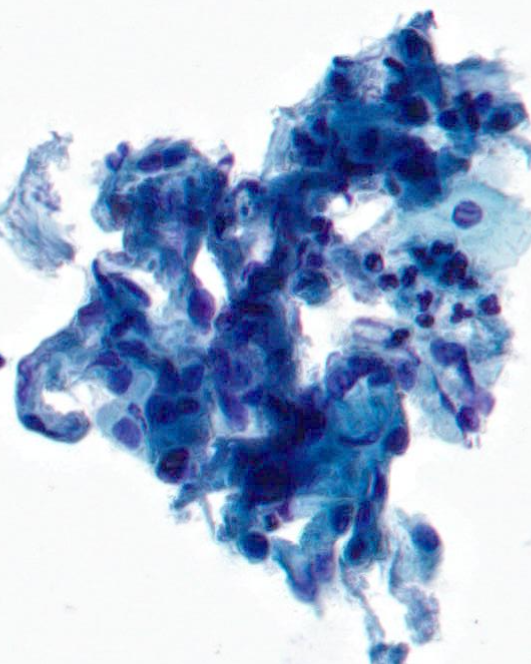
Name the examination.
Cervical cytology, Papanicolaou stain.
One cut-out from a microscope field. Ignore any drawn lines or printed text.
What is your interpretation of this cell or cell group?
Seen here: endocervical cells with repair (category: non-neoplastic finding).